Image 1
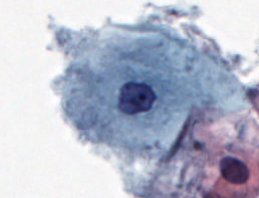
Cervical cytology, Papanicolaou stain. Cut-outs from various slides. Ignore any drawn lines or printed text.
Read as intermediate squamous cell(s).
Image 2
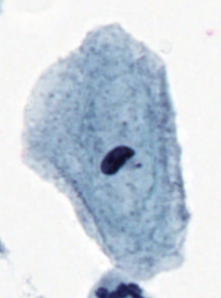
The finding here is intermediate squamous cell(s).
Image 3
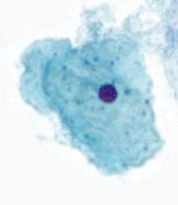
Interpretation: superficial squamous cell(s).
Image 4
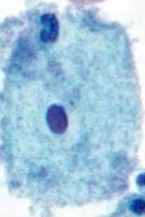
This shows Gardnerella vaginalis.
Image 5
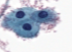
Read as squamous metaplasia.
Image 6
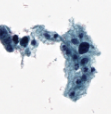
This shows high-grade squamous intraepithelial lesion (HSIL).